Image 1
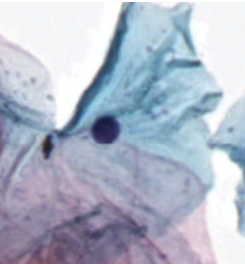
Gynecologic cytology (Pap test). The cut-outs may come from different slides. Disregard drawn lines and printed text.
Finding: superficial squamous cell(s)
Category: normal cellular component
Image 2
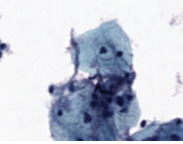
Finding: intermediate squamous cell(s)
Category: normal cellular component
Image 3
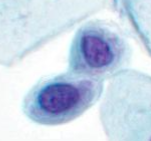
Finding: atypical squamous cells, cannot exclude HSIL (ASC-H)
Category: epithelial cell abnormality, squamous